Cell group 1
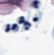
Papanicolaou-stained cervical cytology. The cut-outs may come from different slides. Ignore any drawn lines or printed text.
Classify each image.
The finding here is polymorphonuclear neutrophil(s).
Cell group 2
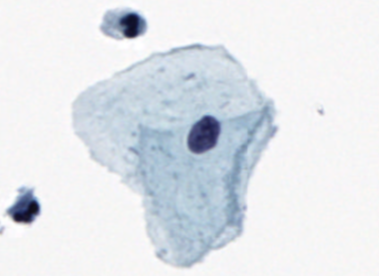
This shows intermediate squamous cell(s).
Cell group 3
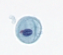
The finding here is parabasal cell(s).
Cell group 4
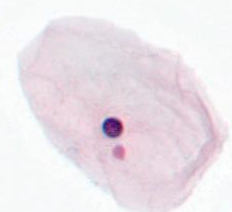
Superficial squamous cell(s). Category: normal cellular component.
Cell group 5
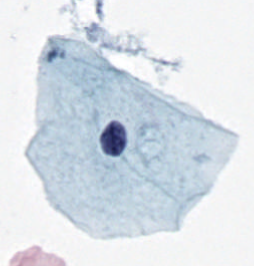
The finding here is intermediate squamous cell(s).
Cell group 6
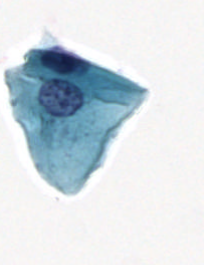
Interpretation: intermediate squamous cell(s).